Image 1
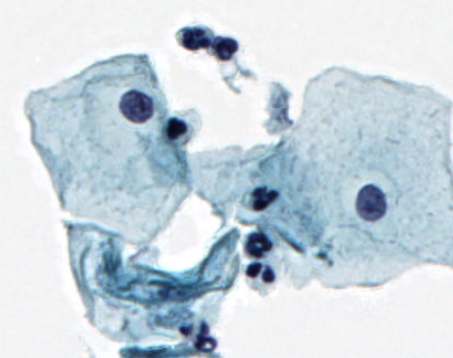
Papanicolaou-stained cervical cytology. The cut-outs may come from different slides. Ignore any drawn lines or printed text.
Finding: intermediate squamous cell(s)
Category: normal cellular component
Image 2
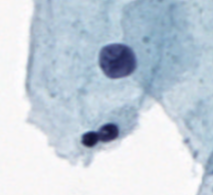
Finding: intermediate squamous cell(s)
Category: normal cellular component
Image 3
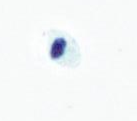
Finding: histiocyte(s)